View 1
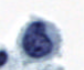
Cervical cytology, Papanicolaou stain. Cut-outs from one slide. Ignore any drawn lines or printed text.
Interpretation: squamous metaplasia.
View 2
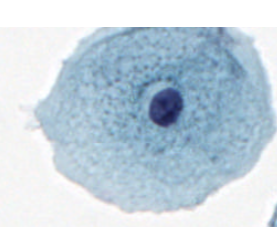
Intermediate squamous cell(s).
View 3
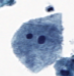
This shows shift in flora suggestive of bacterial vaginosis.
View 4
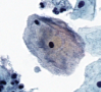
Shift in flora suggestive of bacterial vaginosis.
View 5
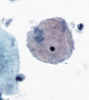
Interpretation: shift in flora suggestive of bacterial vaginosis.
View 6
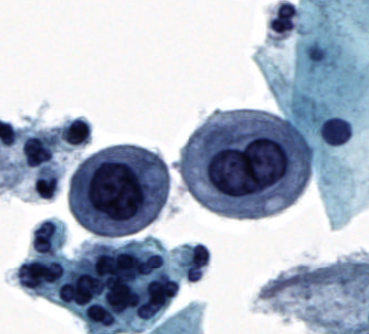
Read as ASC-H.